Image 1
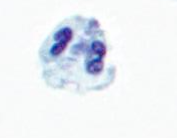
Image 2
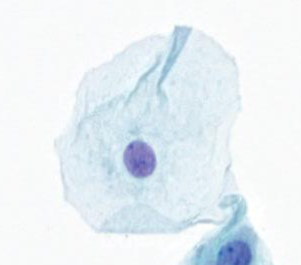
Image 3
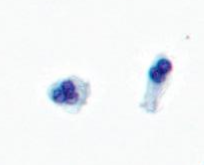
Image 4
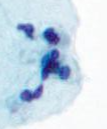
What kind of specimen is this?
Gynecologic cytology (Pap test).
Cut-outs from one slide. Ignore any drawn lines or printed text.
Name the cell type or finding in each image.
Image 1: neutrophil(s)
Image 2: intermediate squamous cell(s)
Image 3: neutrophil(s)
Image 4: neutrophil(s)